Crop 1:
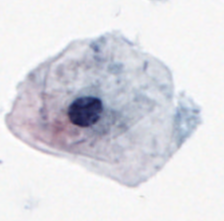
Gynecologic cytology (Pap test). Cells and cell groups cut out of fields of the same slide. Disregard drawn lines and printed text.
Finding: intermediate squamous cell(s)
Category: normal cellular component
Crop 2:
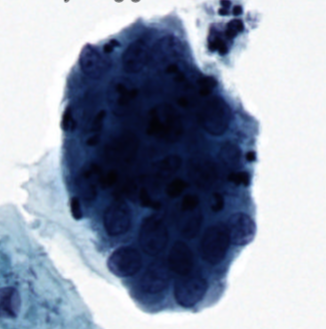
Finding: endometrial cells
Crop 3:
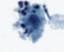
Finding: squamous metaplasia
Category: non-neoplastic finding
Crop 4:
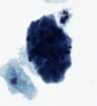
Finding: endometrial cells